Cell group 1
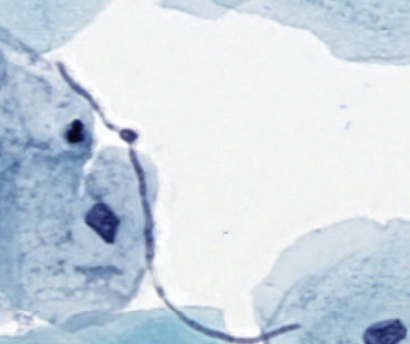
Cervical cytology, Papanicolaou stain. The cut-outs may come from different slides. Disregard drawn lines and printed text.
{"finding": "Candida spp.", "category": "organism"}
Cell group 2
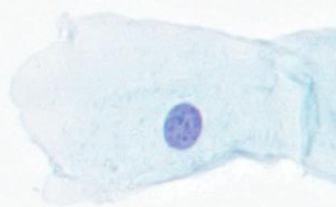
{"finding": "intermediate squamous cell(s)", "category": "normal cellular component"}
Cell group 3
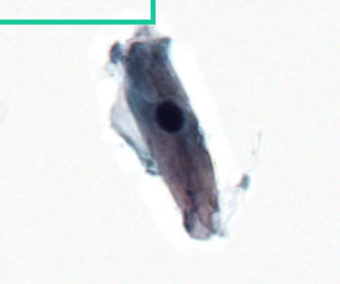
{"finding": "intermediate squamous cell(s)", "category": "normal cellular component"}
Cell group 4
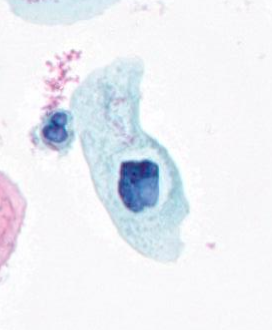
{"finding": "LSIL", "category": "epithelial cell abnormality, squamous"}